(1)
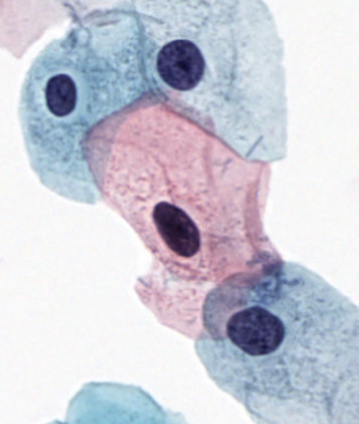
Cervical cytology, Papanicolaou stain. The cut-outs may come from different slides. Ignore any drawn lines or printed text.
Finding: ASC-US
Category: epithelial cell abnormality, squamous
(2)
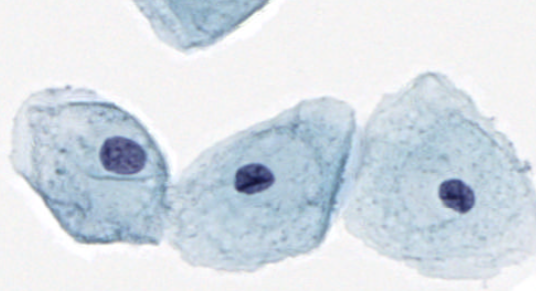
Finding: intermediate squamous cell(s)
Category: normal cellular component
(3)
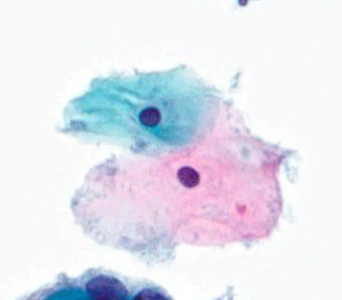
Finding: superficial squamous cell(s)
Category: normal cellular component
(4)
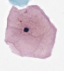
Finding: superficial squamous cell(s)
Category: normal cellular component
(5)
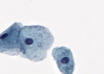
Finding: intermediate squamous cell(s)
Category: normal cellular component
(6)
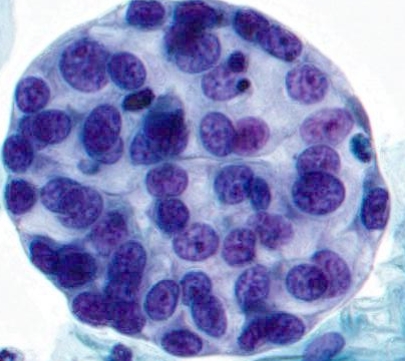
Finding: HSIL
Category: epithelial cell abnormality, squamous
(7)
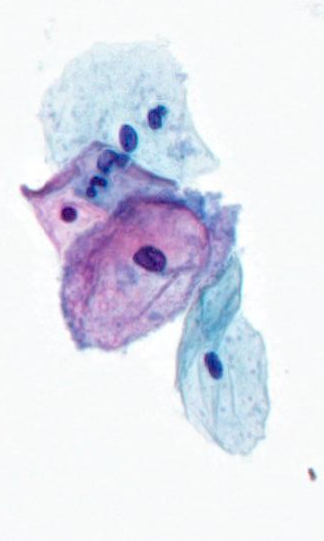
Finding: Gardnerella vaginalis (shift in flora suggestive of bacterial vaginosis)
Category: organism
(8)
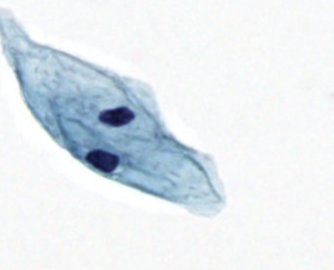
Finding: intermediate squamous cell(s)
Category: normal cellular component